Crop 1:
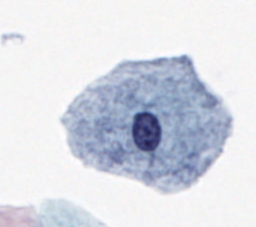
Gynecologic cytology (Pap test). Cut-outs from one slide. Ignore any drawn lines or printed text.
The finding here is intermediate squamous cell(s).
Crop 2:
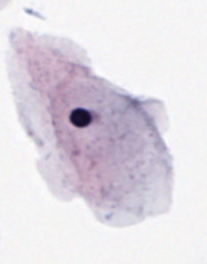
This shows superficial squamous cell(s).
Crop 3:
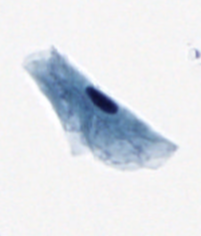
Superficial squamous cell(s).